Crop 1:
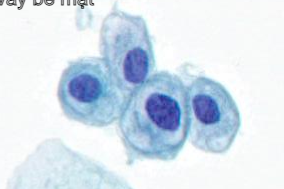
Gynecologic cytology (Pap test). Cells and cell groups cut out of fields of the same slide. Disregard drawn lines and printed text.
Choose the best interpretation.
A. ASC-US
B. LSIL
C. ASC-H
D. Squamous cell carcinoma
C. ASC-H
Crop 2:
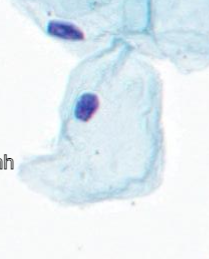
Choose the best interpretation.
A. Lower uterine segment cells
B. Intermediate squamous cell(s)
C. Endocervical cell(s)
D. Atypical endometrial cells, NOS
B. Intermediate squamous cell(s)